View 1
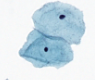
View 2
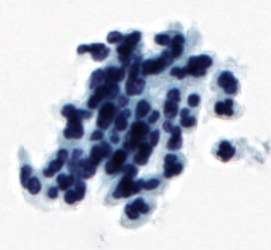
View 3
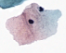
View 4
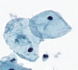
Pap test, light microscopy.
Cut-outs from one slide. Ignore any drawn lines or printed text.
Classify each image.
View 1: superficial squamous cell(s)
View 2: neutrophil(s)
View 3: superficial squamous cell(s)
View 4: superficial squamous cell(s)